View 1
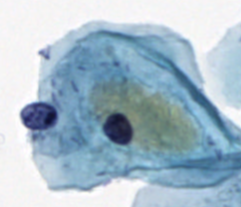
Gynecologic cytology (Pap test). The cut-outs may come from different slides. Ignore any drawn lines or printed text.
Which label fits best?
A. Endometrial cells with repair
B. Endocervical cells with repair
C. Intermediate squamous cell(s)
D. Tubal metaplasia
C. Intermediate squamous cell(s)
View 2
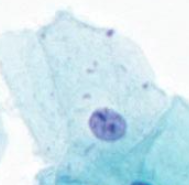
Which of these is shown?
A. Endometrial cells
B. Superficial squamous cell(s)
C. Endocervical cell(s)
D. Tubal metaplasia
B. Superficial squamous cell(s)